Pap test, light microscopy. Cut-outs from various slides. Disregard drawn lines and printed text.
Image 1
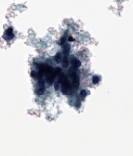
{"finding": "HSIL", "category": "epithelial cell abnormality, squamous"}
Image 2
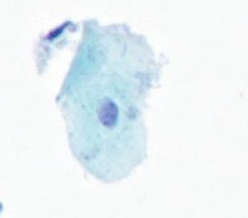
{"finding": "intermediate squamous cell(s)", "category": "normal cellular component"}
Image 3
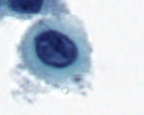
{"finding": "parabasal cell(s)", "category": "normal cellular component"}